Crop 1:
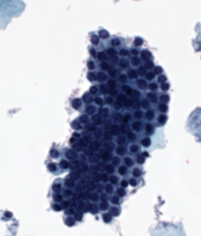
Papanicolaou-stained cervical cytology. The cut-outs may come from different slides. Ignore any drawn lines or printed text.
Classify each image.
This shows endocervical glandular cell(s).
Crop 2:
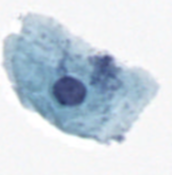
Intermediate squamous cell(s).
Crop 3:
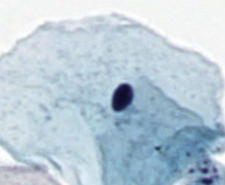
Seen here: intermediate squamous cell(s) (category: normal cellular component).
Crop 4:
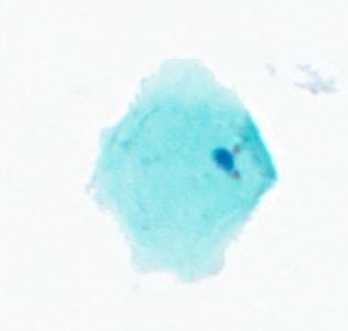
Superficial squamous cell(s). Category: normal cellular component.
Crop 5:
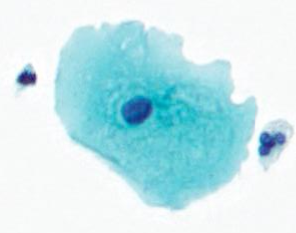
Seen here: intermediate squamous cell(s) (category: normal cellular component).